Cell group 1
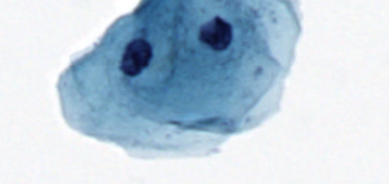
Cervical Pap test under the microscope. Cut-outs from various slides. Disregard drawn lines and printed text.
{"finding": "intermediate squamous cell(s)", "category": "normal cellular component"}
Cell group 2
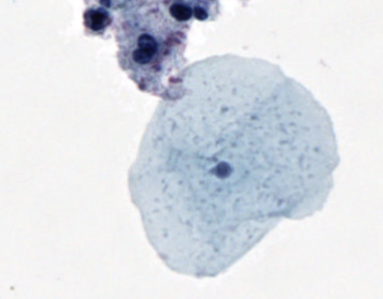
{"finding": "superficial squamous cell(s)", "category": "normal cellular component"}
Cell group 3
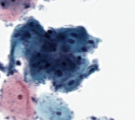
{"finding": "Gardnerella vaginalis", "category": "organism"}
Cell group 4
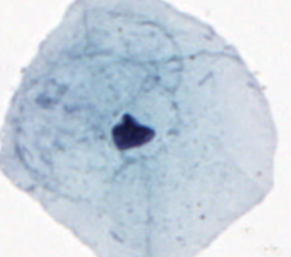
{"finding": "superficial squamous cell(s)", "category": "normal cellular component"}
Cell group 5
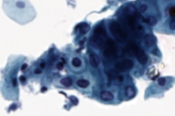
{"finding": "LSIL", "category": "epithelial cell abnormality, squamous"}